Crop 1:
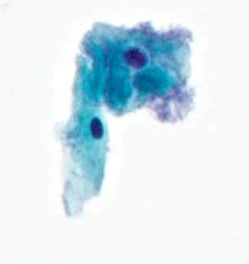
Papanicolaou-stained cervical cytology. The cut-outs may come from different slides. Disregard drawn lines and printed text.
Interpretation: shift in flora suggestive of bacterial vaginosis.
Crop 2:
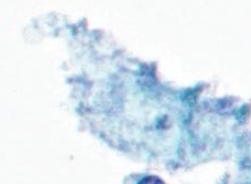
This shows shift in flora suggestive of bacterial vaginosis.
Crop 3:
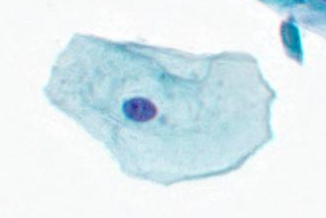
Read as intermediate squamous cell(s).
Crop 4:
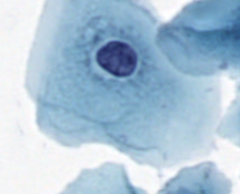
Interpretation: intermediate squamous cell(s).